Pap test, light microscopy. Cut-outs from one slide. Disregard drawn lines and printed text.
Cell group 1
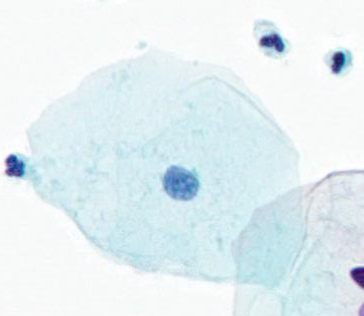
{"finding": "intermediate squamous cell(s)", "category": "normal cellular component"}
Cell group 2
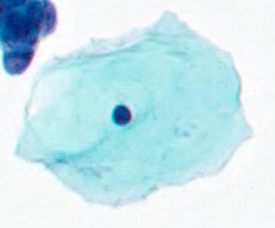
{"finding": "superficial squamous cell(s)", "category": "normal cellular component"}
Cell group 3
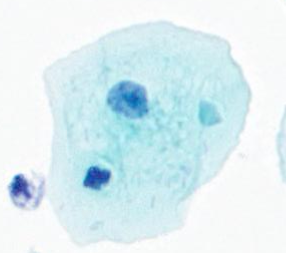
{"finding": "intermediate squamous cell(s)", "category": "normal cellular component"}
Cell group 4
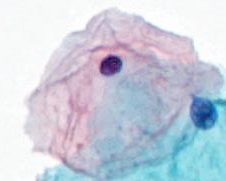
{"finding": "superficial squamous cell(s)", "category": "normal cellular component"}
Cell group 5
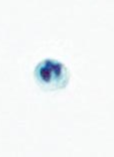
{"finding": "neutrophil(s)"}
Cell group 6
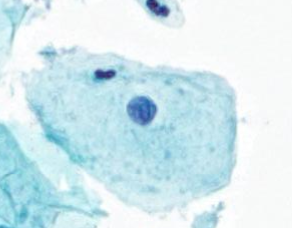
{"finding": "intermediate squamous cell(s)", "category": "normal cellular component"}